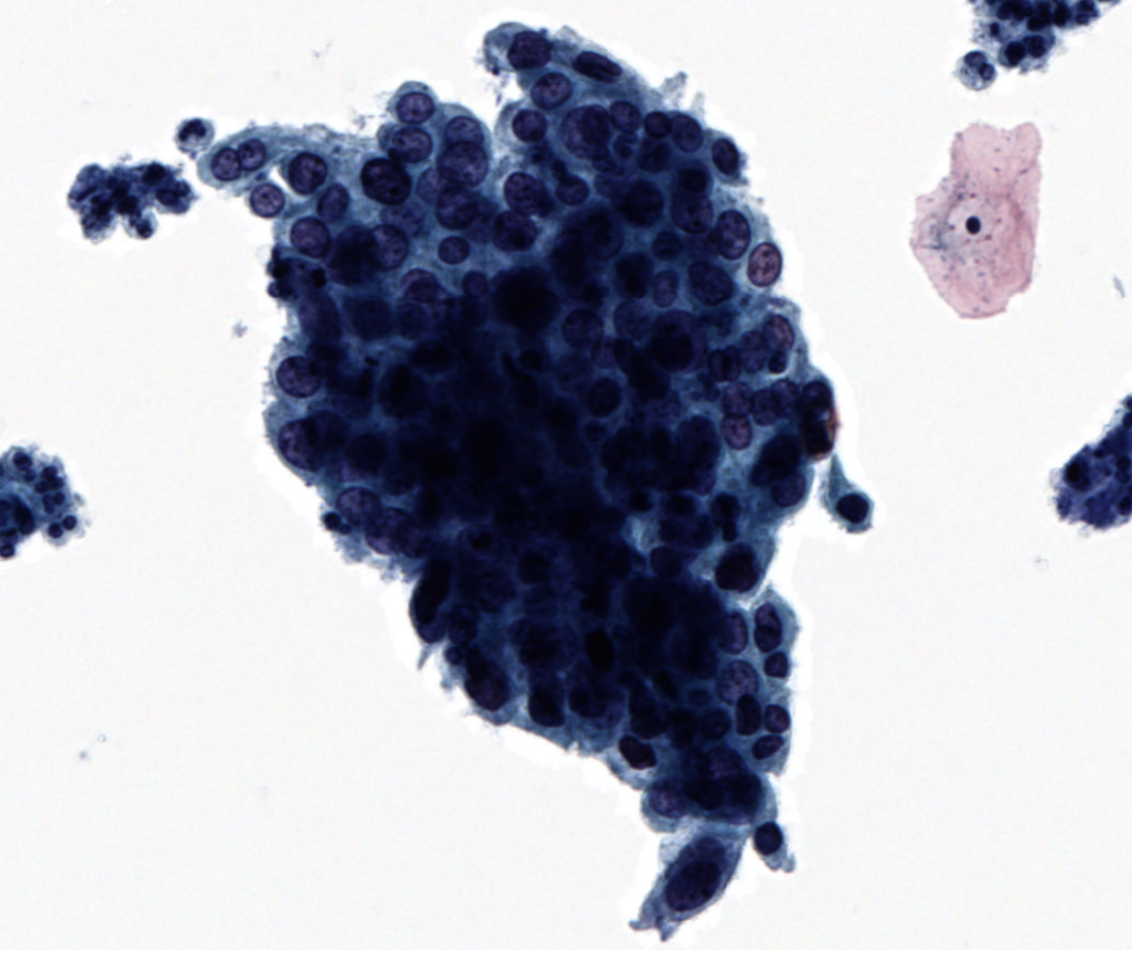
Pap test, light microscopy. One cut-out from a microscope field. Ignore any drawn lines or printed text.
Finding: high-grade squamous intraepithelial lesion (HSIL)
Category: epithelial cell abnormality, squamous